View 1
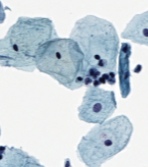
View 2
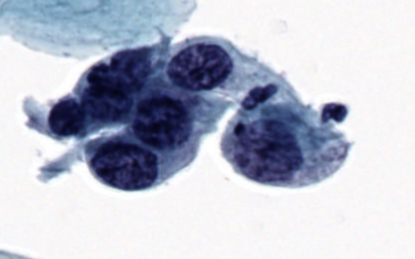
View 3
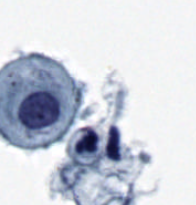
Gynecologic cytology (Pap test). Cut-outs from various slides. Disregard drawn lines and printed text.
View 1: intermediate squamous cell(s)
View 2: HSIL
View 3: squamous metaplasia